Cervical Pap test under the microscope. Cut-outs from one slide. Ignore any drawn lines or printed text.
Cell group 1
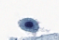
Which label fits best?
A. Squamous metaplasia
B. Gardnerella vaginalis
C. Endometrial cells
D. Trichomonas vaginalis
A. Squamous metaplasia
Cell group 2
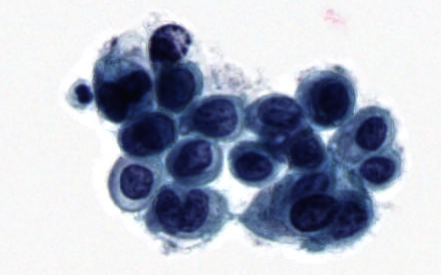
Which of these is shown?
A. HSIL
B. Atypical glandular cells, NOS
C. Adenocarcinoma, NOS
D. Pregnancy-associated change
A. HSIL
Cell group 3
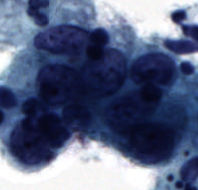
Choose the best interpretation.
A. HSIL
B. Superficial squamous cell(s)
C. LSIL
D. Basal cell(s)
A. HSIL